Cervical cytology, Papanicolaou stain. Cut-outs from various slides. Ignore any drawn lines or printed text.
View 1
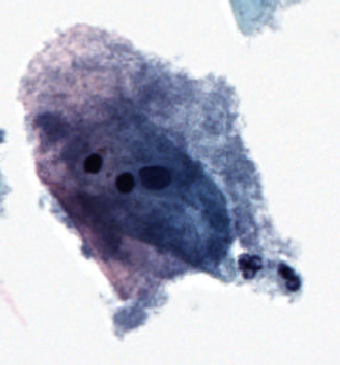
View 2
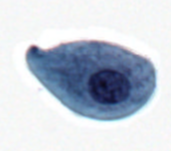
View 1: shift in flora suggestive of bacterial vaginosis
View 2: squamous metaplasia